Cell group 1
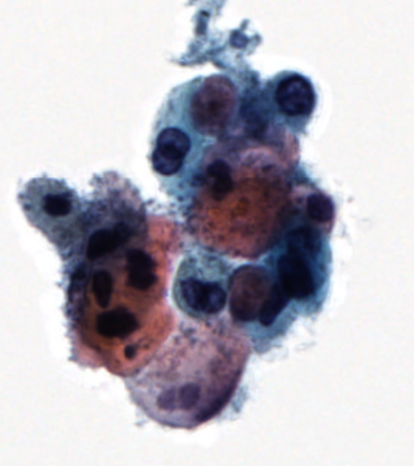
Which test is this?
Gynecologic cytology (Pap test).
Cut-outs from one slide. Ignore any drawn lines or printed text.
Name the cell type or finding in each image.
Seen here: high-grade squamous intraepithelial lesion (HSIL) (category: epithelial cell abnormality, squamous).
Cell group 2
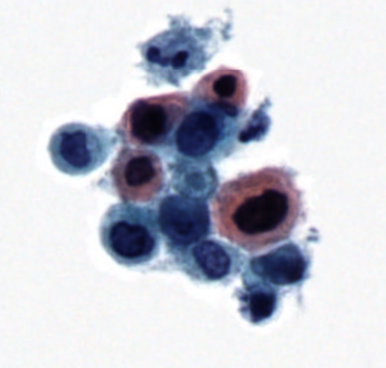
High-grade squamous intraepithelial lesion (HSIL).
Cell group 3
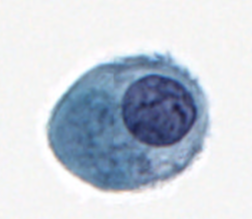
ASC-H.